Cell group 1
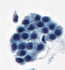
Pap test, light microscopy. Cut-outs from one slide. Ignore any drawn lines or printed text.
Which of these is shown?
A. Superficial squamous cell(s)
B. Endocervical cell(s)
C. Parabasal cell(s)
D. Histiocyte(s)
B. Endocervical cell(s)
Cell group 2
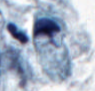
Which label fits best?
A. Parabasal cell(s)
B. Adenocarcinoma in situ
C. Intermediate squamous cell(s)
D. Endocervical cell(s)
D. Endocervical cell(s)